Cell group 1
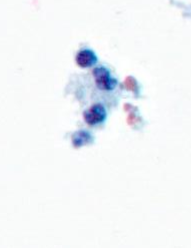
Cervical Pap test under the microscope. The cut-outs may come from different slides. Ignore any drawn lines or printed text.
Finding: neutrophil(s)
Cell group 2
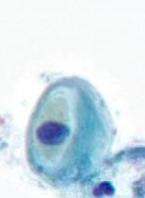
Finding: squamous cell(s) with a perinuclear halo
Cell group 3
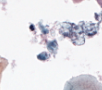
Finding: Trichomonas vaginalis
Category: organism
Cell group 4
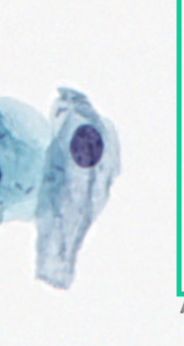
Finding: intermediate squamous cell(s)
Category: normal cellular component